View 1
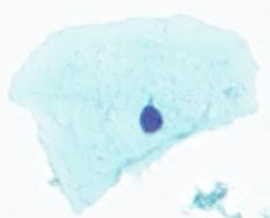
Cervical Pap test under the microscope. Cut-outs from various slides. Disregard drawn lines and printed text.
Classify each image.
The finding here is superficial squamous cell(s).
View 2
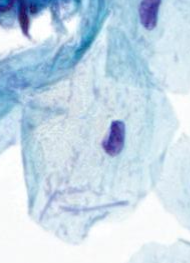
ASC-US.
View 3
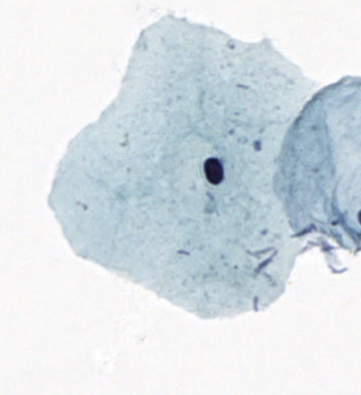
The finding here is superficial squamous cell(s).